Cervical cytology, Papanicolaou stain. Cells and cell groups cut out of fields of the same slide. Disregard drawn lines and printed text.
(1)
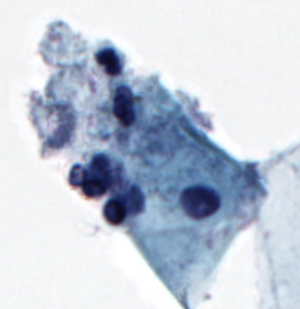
Gardnerella vaginalis. Category: organism.
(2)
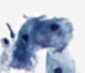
This shows Gardnerella vaginalis.
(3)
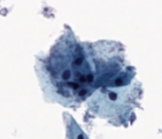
Seen here: Gardnerella vaginalis (category: organism).
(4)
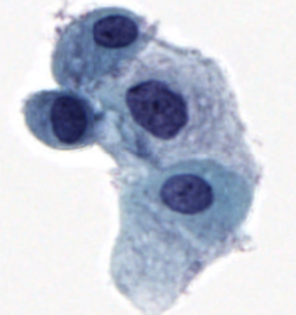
Squamous metaplasia.
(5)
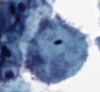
Gardnerella vaginalis.
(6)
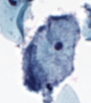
Gardnerella vaginalis. Category: organism.
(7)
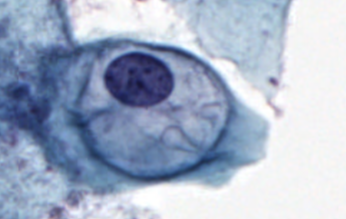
Read as LSIL.
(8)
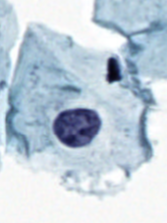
Intermediate squamous cell(s). Category: normal cellular component.